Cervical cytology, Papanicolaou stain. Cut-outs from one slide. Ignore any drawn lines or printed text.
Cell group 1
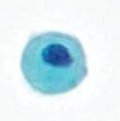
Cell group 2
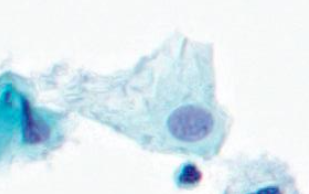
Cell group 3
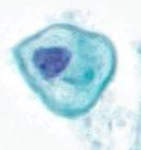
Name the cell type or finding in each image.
Cell group 1: squamous metaplasia
Cell group 2: intermediate squamous cell(s)
Cell group 3: ASC-US